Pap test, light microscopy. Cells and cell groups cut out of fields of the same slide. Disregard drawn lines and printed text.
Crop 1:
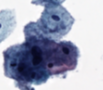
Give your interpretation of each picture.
The finding here is Gardnerella vaginalis.
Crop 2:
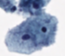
Gardnerella vaginalis. Category: organism.
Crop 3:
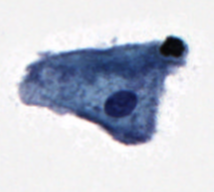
This shows intermediate squamous cell(s).
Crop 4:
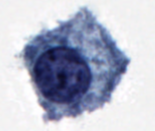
Atypical squamous cells, cannot exclude HSIL (ASC-H). Category: epithelial cell abnormality, squamous.
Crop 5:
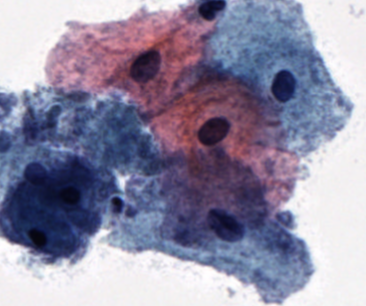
Interpretation: intermediate squamous cell(s).
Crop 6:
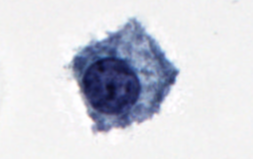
This shows atypical squamous cells, cannot exclude HSIL (ASC-H).